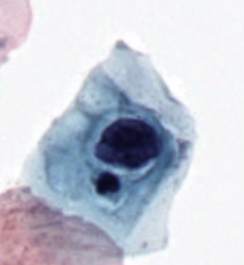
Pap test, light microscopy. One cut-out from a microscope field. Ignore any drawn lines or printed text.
The finding here is LSIL.